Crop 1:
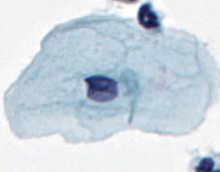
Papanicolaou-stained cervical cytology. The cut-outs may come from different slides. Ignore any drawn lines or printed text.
{"finding": "intermediate squamous cell(s)", "category": "normal cellular component"}
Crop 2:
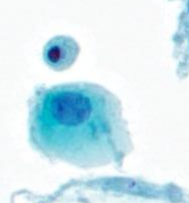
{"finding": "squamous metaplasia", "category": "non-neoplastic finding"}